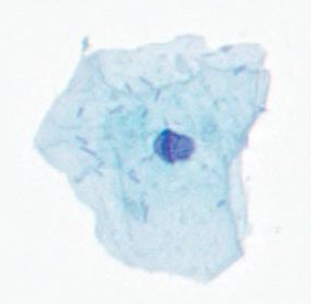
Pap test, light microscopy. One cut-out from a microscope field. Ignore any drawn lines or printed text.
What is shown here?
This shows intermediate squamous cell(s).